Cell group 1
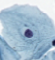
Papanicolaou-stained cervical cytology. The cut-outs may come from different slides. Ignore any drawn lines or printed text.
{"finding": "intermediate squamous cell(s)", "category": "normal cellular component"}
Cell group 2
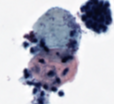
{"finding": "Gardnerella vaginalis", "category": "organism"}